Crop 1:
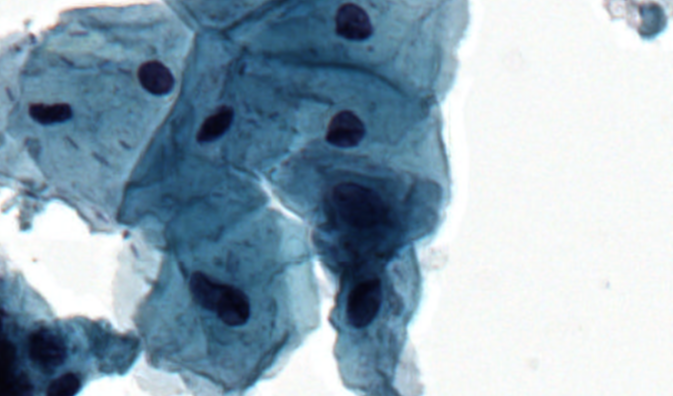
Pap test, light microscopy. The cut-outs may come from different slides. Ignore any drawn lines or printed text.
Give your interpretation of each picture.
Intermediate squamous cell(s). Category: normal cellular component.
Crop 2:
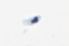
Endocervical cell(s).
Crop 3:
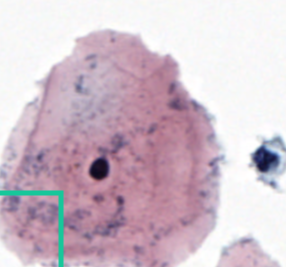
Gardnerella vaginalis. Category: organism.
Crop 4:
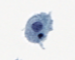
Squamous metaplasia.